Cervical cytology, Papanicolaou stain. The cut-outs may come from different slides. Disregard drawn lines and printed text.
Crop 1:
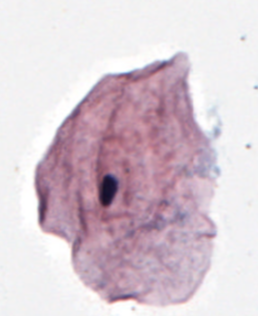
{"finding": "superficial squamous cell(s)", "category": "normal cellular component"}
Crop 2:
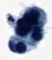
{"finding": "ASC-H", "category": "epithelial cell abnormality, squamous"}
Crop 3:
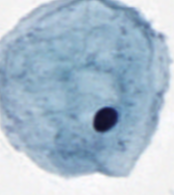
{"finding": "superficial squamous cell(s)", "category": "normal cellular component"}
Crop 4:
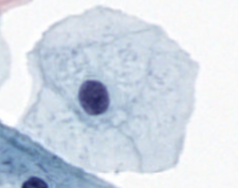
{"finding": "intermediate squamous cell(s)", "category": "normal cellular component"}
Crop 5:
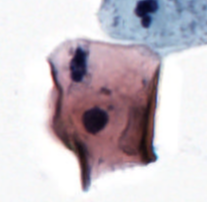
{"finding": "superficial squamous cell(s)", "category": "normal cellular component"}
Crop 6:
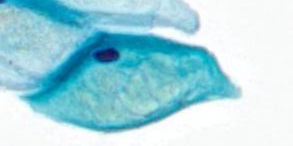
{"finding": "superficial squamous cell(s)", "category": "normal cellular component"}
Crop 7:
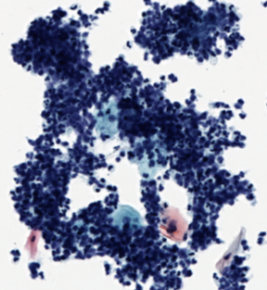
{"finding": "neutrophil(s)"}
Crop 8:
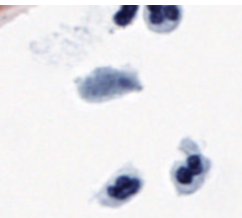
{"finding": "Trichomonas vaginalis", "category": "organism"}